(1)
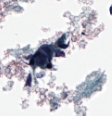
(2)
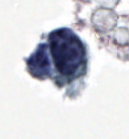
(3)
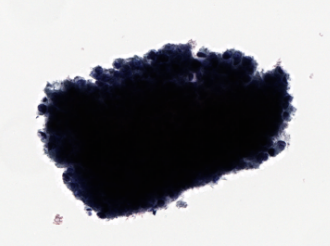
Pap test, light microscopy.
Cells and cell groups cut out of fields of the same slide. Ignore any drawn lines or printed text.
Image 1: HSIL
Image 2: HSIL
Image 3: HSIL